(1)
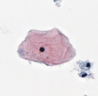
Cervical Pap test under the microscope.
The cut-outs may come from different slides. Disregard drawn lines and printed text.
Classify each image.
Interpretation: superficial squamous cell(s).
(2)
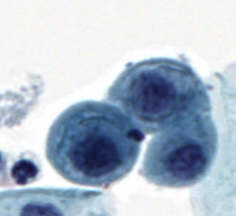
Interpretation: squamous metaplasia.
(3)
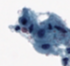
The finding here is squamous metaplasia.
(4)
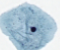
Superficial squamous cell(s). Category: normal cellular component.
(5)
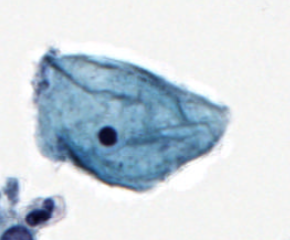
Superficial squamous cell(s). Category: normal cellular component.
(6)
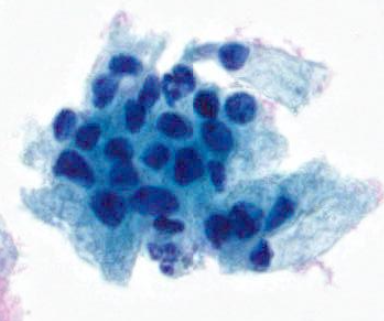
Endocervical glandular cell(s).